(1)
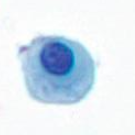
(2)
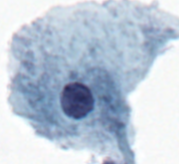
Cervical Pap test under the microscope.
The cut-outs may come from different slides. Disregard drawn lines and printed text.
Image 1: parabasal cell(s)
Image 2: intermediate squamous cell(s)